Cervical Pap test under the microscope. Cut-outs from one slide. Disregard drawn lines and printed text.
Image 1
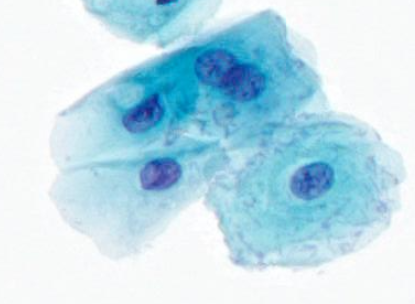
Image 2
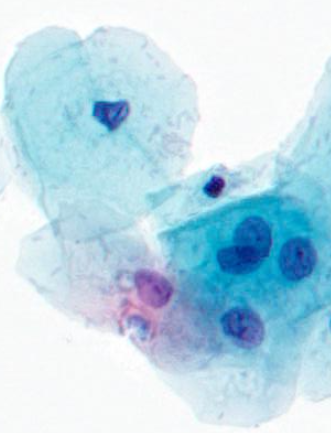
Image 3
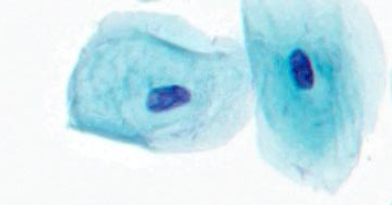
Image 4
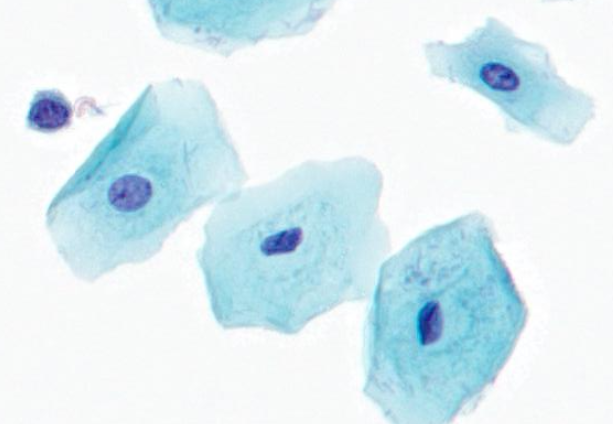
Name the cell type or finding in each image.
Image 1: intermediate squamous cell(s)
Image 2: intermediate squamous cell(s)
Image 3: intermediate squamous cell(s)
Image 4: intermediate squamous cell(s)